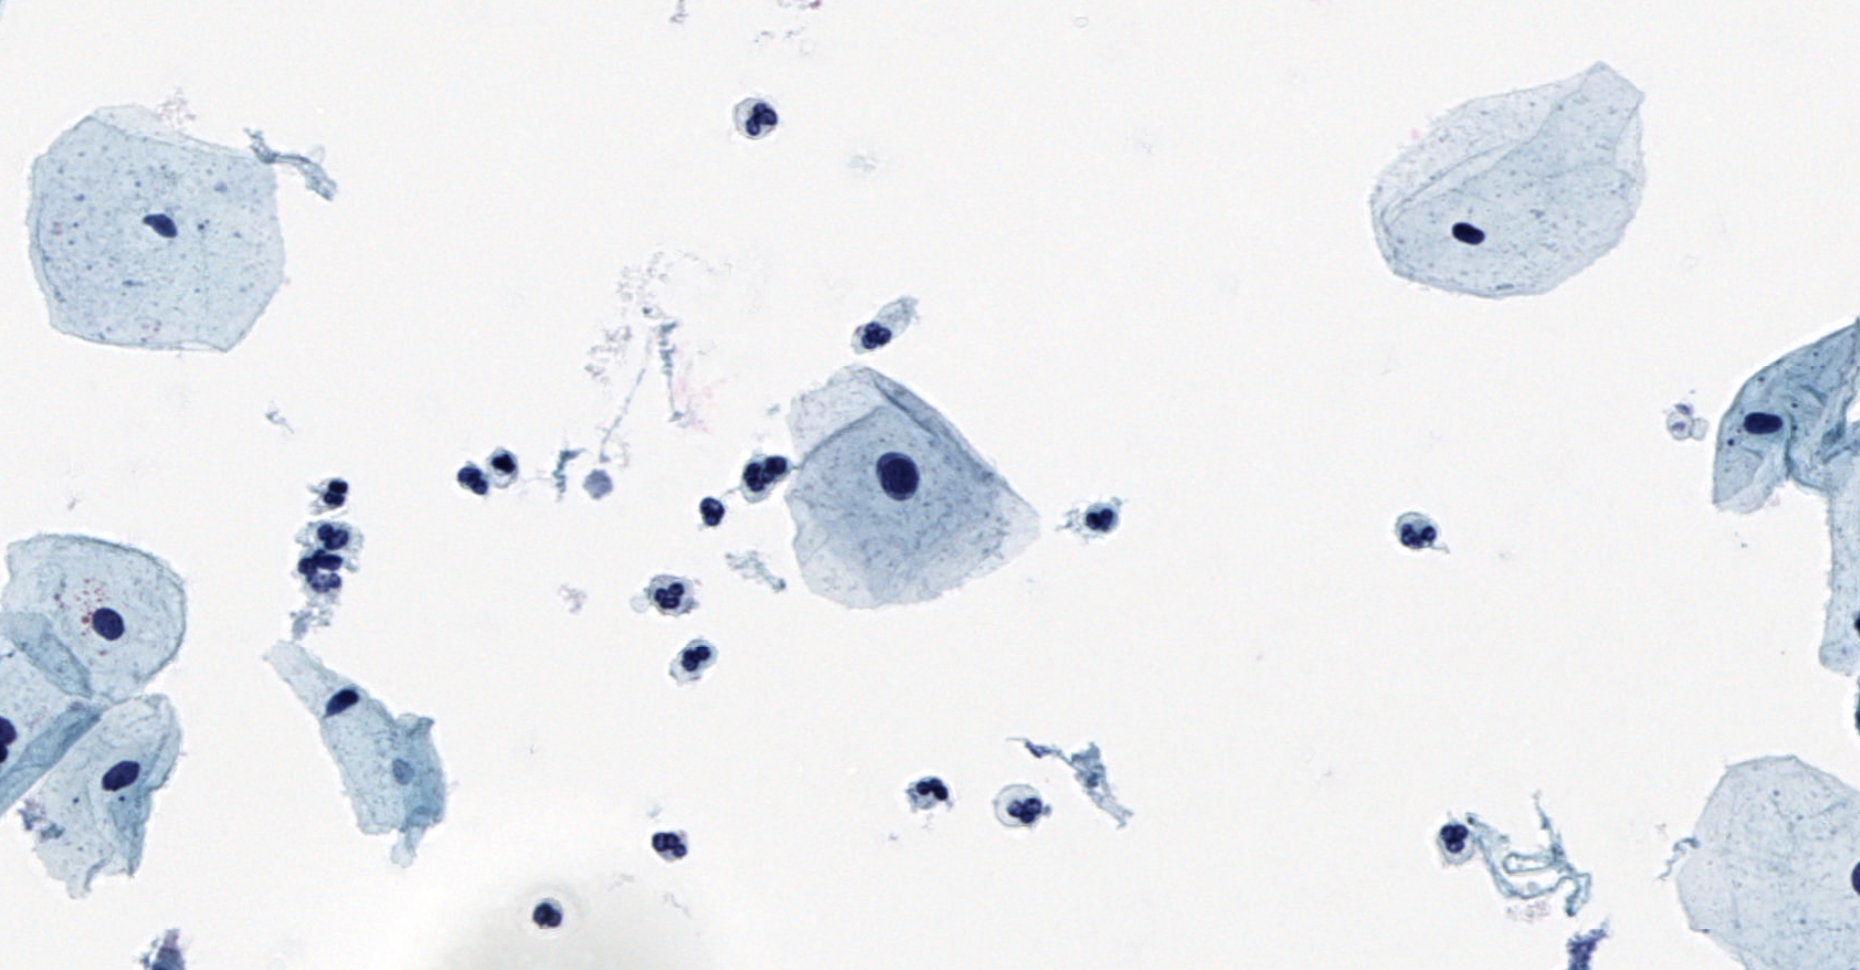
Gynecologic cytology (Pap test).
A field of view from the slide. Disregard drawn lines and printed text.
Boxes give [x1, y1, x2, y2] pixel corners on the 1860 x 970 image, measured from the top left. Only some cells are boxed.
1. Superficial squamous cell(s): [15, 88, 376, 412]
2. Intermediate squamous cell(s): [15, 519, 465, 934]
3. Neutrophil(s): [444, 429, 551, 508]
4. Neutrophil(s): [594, 810, 756, 906]
5. Neutrophil(s): [631, 567, 728, 700]
6. Neutrophil(s): [686, 77, 846, 174]
7. Intermediate squamous cell(s): [750, 340, 1117, 624]
8. Neutrophil(s): [876, 755, 1084, 884]
9. Superficial squamous cell(s): [1361, 40, 1696, 340]
10. Neutrophil(s): [1368, 490, 1495, 600]